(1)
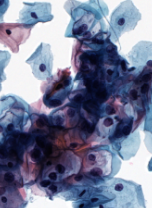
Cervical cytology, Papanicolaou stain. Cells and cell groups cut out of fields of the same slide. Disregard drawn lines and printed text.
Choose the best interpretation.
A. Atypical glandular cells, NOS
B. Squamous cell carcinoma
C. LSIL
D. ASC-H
C. LSIL
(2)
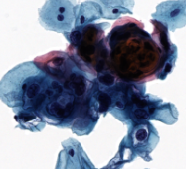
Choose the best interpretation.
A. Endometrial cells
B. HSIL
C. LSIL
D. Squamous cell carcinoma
C. LSIL
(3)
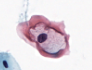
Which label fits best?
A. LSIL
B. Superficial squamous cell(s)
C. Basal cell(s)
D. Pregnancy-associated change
A. LSIL